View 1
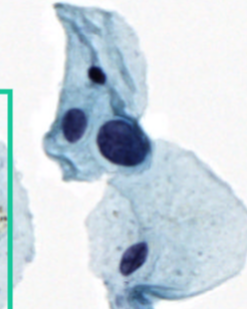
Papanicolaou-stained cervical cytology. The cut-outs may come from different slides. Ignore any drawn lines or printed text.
Finding: low-grade squamous intraepithelial lesion (LSIL)
Category: epithelial cell abnormality, squamous
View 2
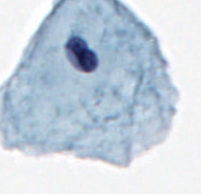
Finding: intermediate squamous cell(s)
Category: normal cellular component
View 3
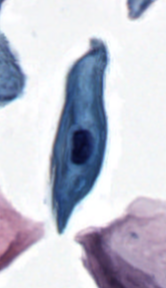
Finding: squamous metaplasia
Category: non-neoplastic finding